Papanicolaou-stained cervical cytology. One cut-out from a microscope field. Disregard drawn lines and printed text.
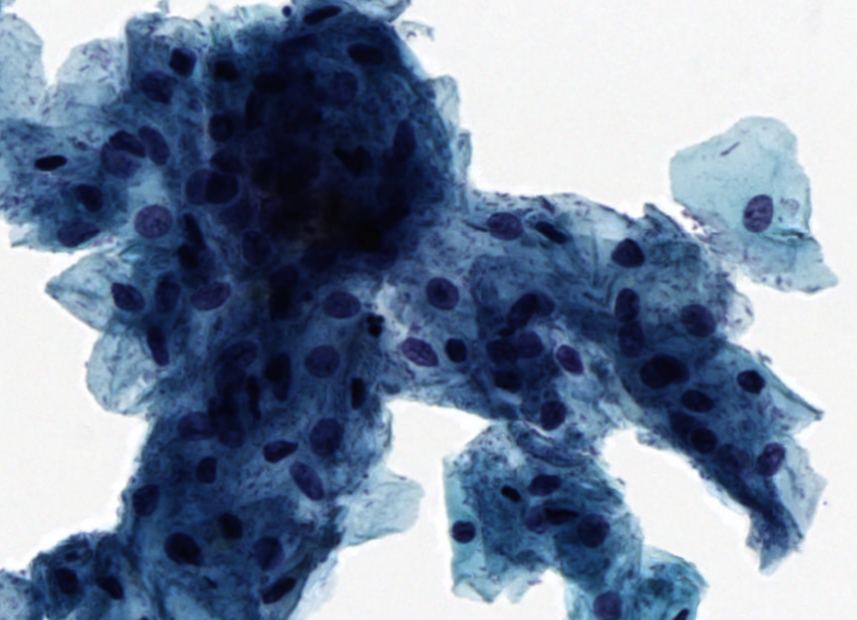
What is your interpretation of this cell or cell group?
Seen here: intermediate squamous cell(s) (category: normal cellular component).